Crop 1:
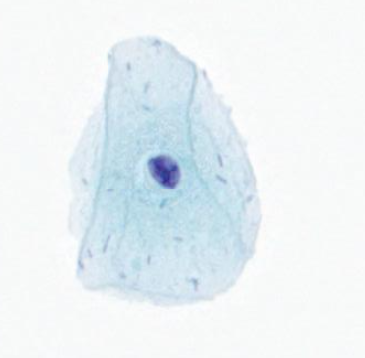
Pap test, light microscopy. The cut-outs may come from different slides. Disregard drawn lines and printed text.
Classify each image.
Intermediate squamous cell(s). Category: normal cellular component.
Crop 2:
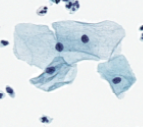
Intermediate squamous cell(s). Category: normal cellular component.
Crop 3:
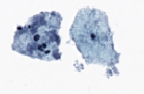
Read as Gardnerella vaginalis (shift in flora suggestive of bacterial vaginosis).
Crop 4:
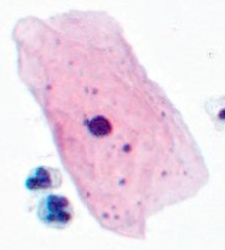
This shows superficial squamous cell(s).